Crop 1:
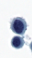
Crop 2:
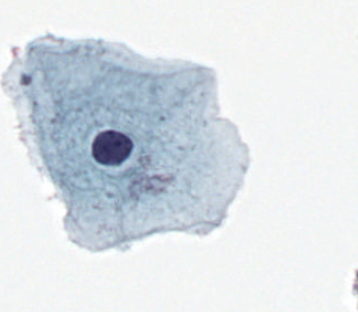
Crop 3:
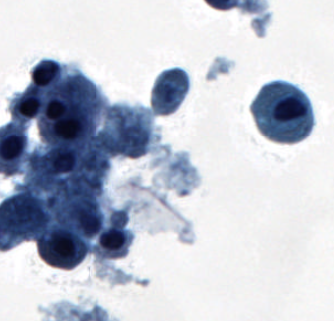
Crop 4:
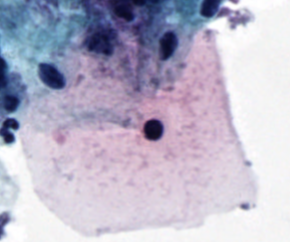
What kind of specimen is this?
Pap test, light microscopy.
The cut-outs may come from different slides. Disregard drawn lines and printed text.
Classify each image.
Crop 1: high-grade squamous intraepithelial lesion (HSIL)
Crop 2: intermediate squamous cell(s)
Crop 3: parabasal cell(s)
Crop 4: superficial squamous cell(s)